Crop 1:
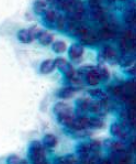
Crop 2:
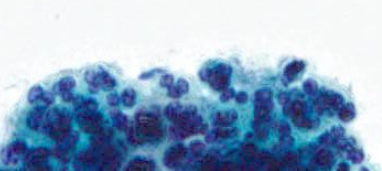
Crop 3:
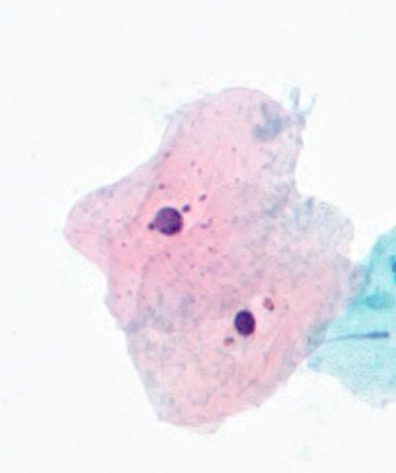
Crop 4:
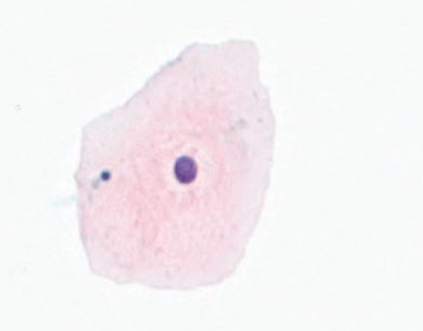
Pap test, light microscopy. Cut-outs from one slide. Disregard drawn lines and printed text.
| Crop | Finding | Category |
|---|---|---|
| 1 | polymorphonuclear neutrophil(s) | - |
| 2 | polymorphonuclear neutrophil(s) | - |
| 3 | superficial squamous cell(s) | normal cellular component |
| 4 | superficial squamous cell(s) | normal cellular component |